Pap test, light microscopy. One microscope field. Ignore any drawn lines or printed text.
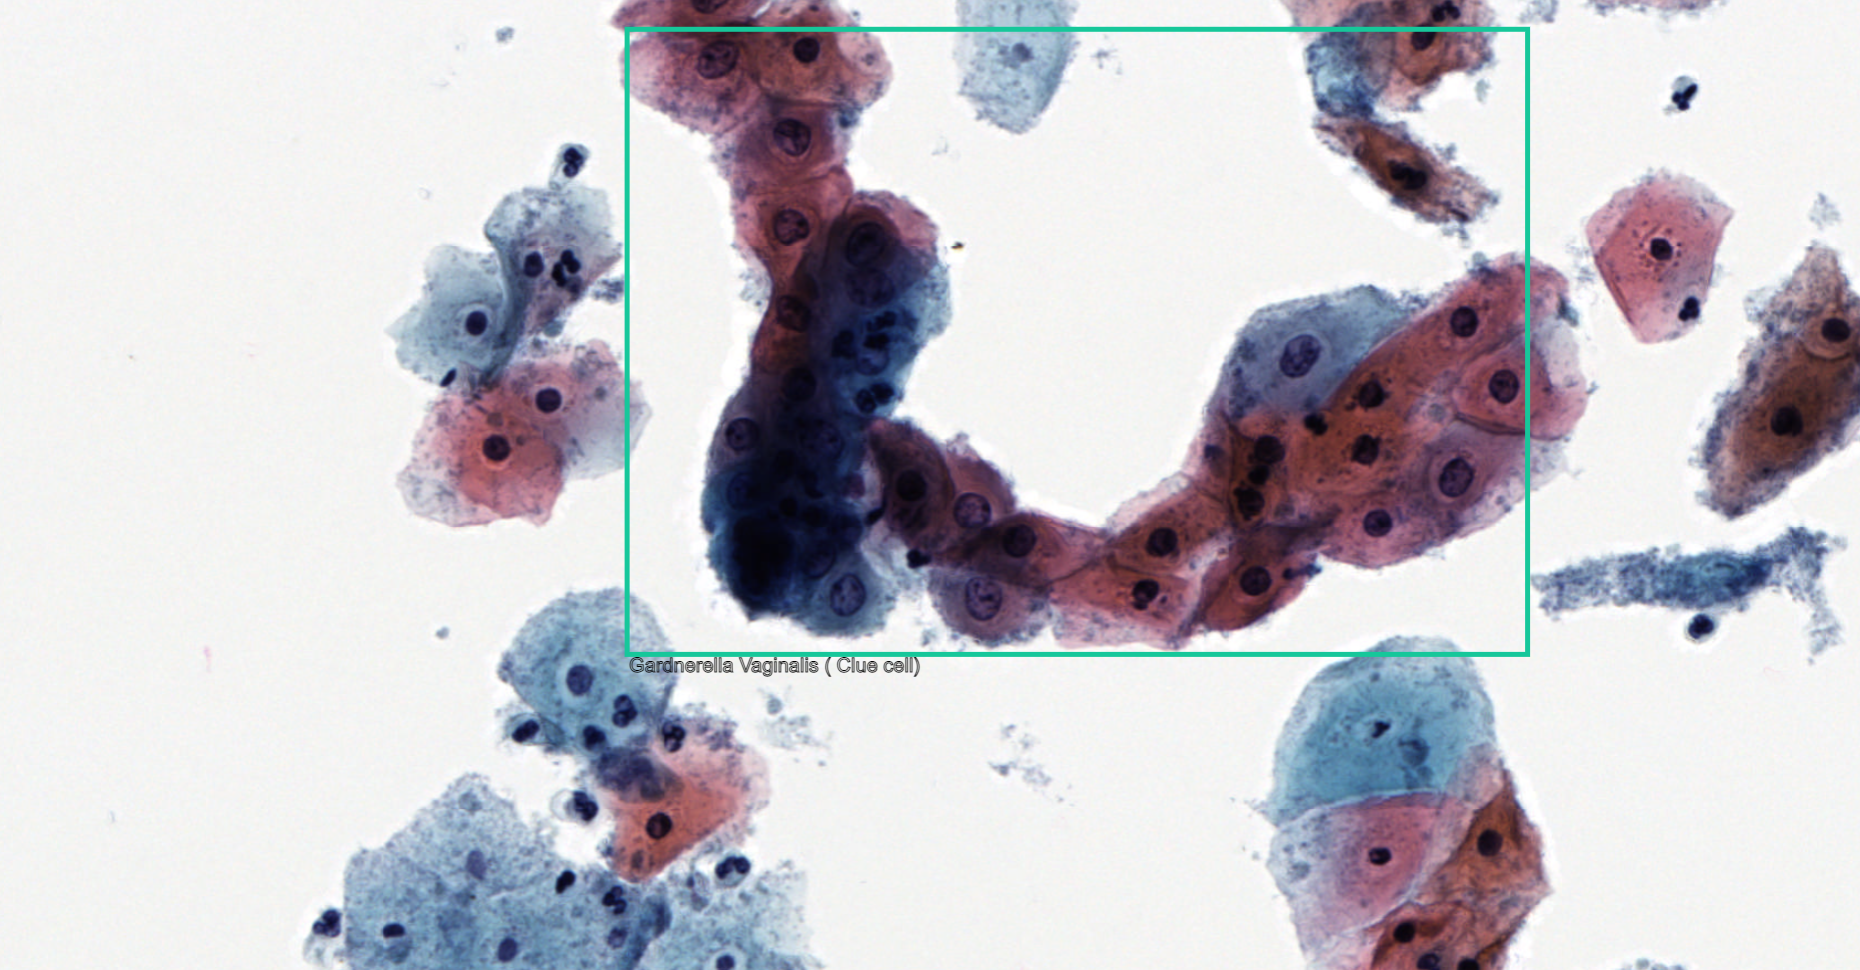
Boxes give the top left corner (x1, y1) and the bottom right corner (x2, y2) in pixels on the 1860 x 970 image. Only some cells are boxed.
- x1=627, y1=29, x2=1528, y2=654: shift in flora suggestive of bacterial vaginosis
- x1=1693, y1=223, x2=1860, y2=538: shift in flora suggestive of bacterial vaginosis